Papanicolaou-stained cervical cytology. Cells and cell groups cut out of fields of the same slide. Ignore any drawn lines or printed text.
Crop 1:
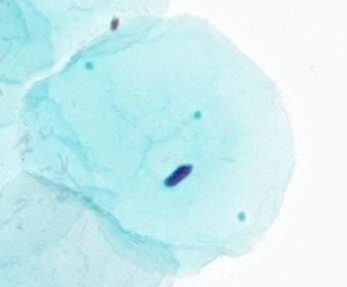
Finding: superficial squamous cell(s)
Category: normal cellular component
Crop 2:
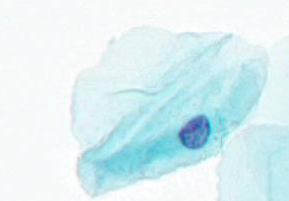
Finding: intermediate squamous cell(s)
Category: normal cellular component
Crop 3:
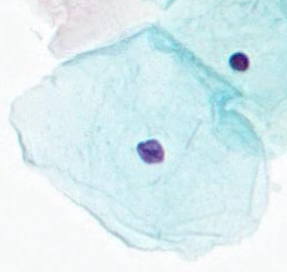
Finding: intermediate squamous cell(s)
Category: normal cellular component
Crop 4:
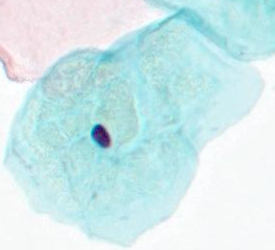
Finding: superficial squamous cell(s)
Category: normal cellular component
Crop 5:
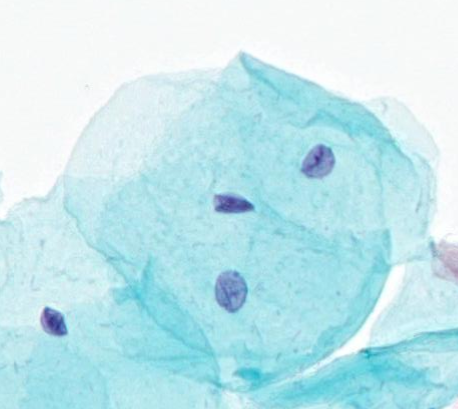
Finding: intermediate squamous cell(s)
Category: normal cellular component
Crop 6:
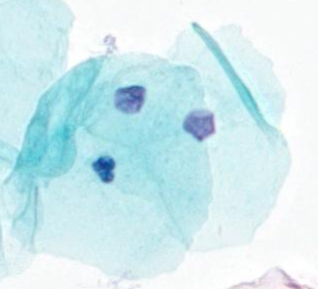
Finding: intermediate squamous cell(s)
Category: normal cellular component
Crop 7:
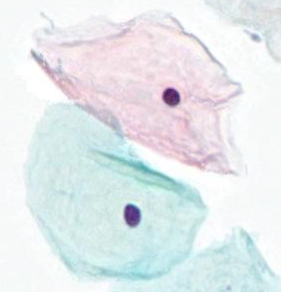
Finding: superficial squamous cell(s)
Category: normal cellular component
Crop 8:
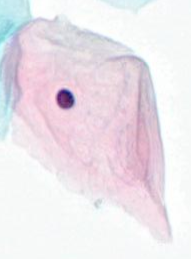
Finding: superficial squamous cell(s)
Category: normal cellular component